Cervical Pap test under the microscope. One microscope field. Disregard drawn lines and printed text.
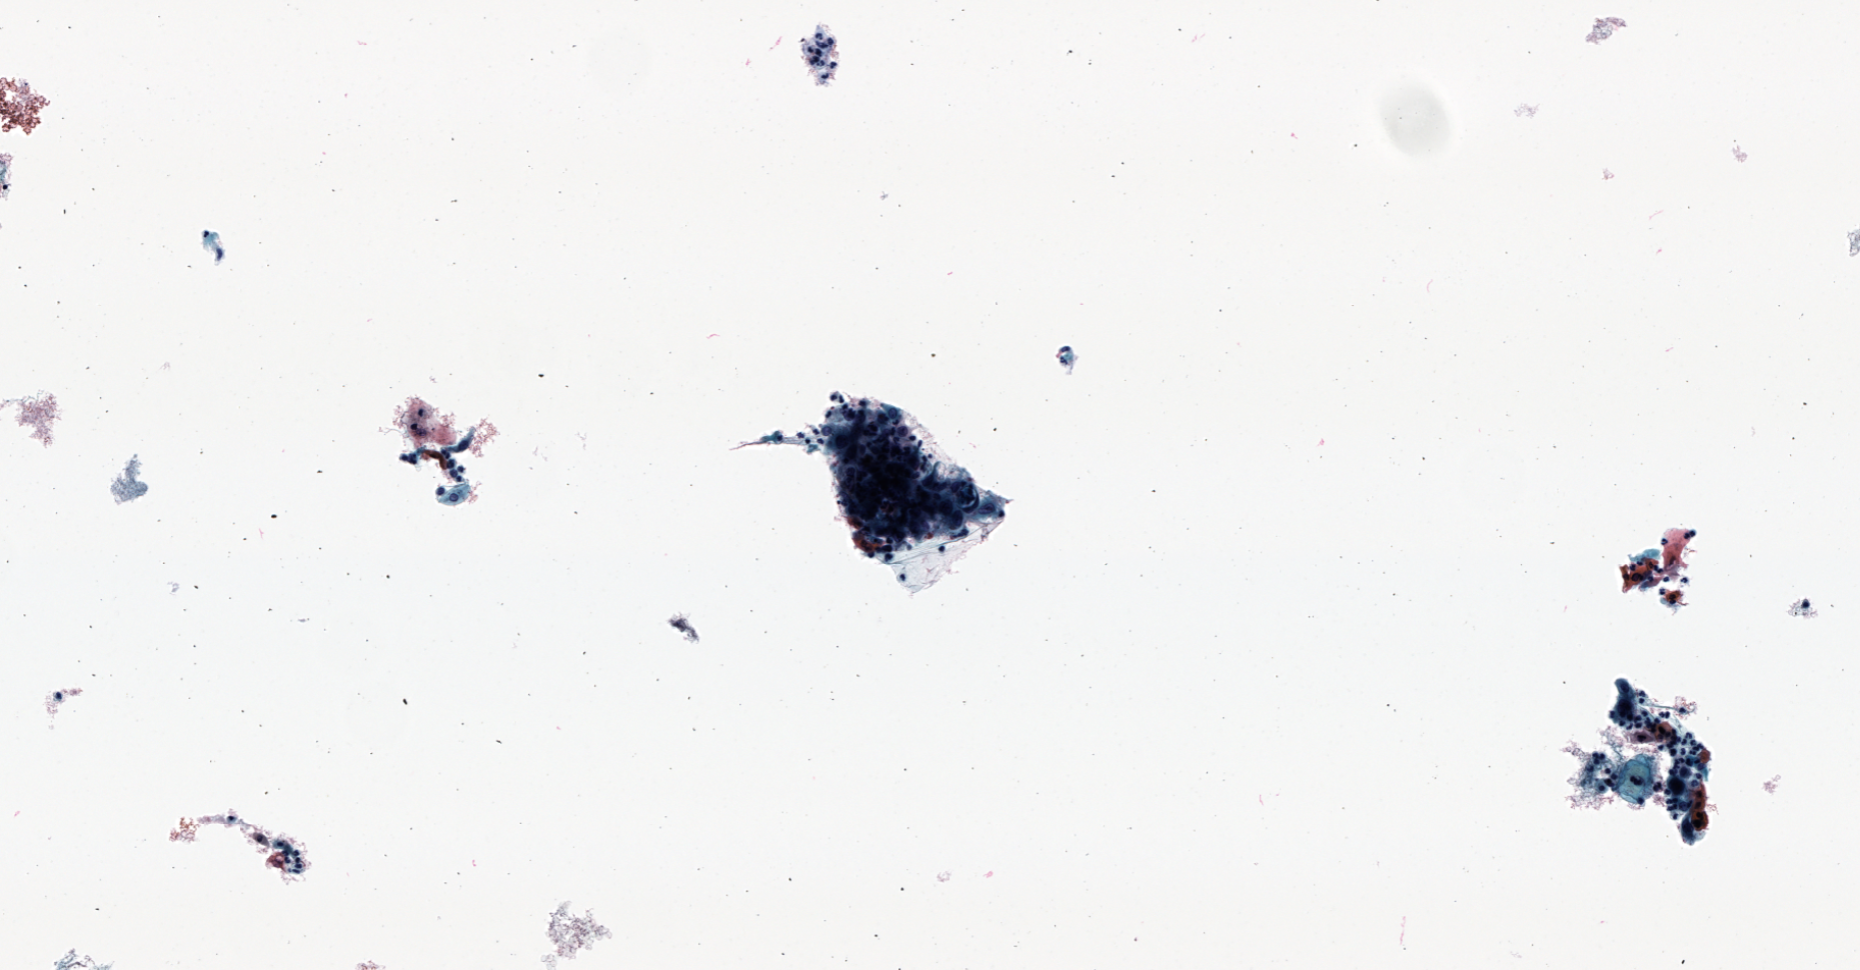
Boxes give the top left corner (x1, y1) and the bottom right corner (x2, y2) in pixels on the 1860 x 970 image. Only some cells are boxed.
1. HSIL: x1=401, y1=389, x2=529, y2=500
2. Squamous cell carcinoma (SCC): x1=1545, y1=638, x2=1766, y2=851
3. ASC-H: x1=1620, y1=558, x2=1666, y2=592